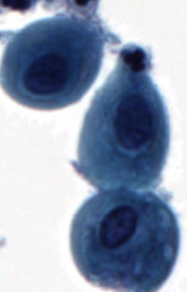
Papanicolaou-stained cervical cytology.
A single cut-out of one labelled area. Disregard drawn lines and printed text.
Seen here: squamous metaplasia (category: non-neoplastic finding).